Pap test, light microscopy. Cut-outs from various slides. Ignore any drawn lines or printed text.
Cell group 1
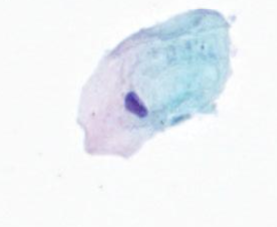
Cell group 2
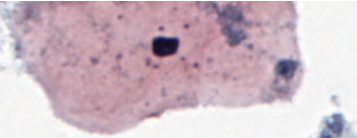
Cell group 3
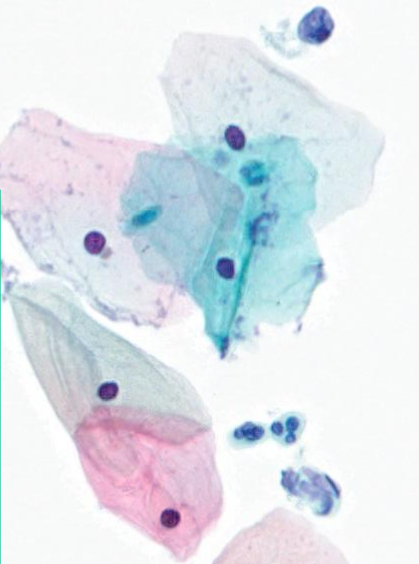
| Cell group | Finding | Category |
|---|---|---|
| 1 | superficial squamous cell(s) | normal cellular component |
| 2 | superficial squamous cell(s) | normal cellular component |
| 3 | superficial squamous cell(s) | normal cellular component |